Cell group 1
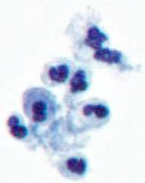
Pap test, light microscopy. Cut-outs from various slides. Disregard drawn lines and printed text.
Interpretation: neutrophil(s).
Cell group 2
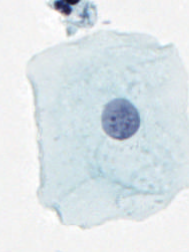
Intermediate squamous cell(s). Category: normal cellular component.
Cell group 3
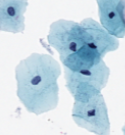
Intermediate squamous cell(s). Category: normal cellular component.
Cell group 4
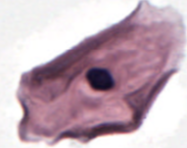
Read as superficial squamous cell(s).
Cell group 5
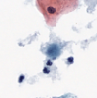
Interpretation: Trichomonas vaginalis.
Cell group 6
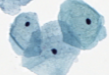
This shows superficial squamous cell(s).
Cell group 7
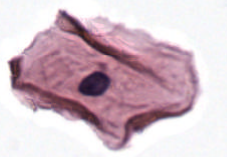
This shows superficial squamous cell(s).
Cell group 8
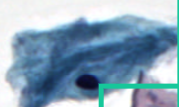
Interpretation: superficial squamous cell(s).